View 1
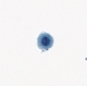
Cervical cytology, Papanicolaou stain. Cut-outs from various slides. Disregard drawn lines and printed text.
Parabasal cell(s). Category: normal cellular component.
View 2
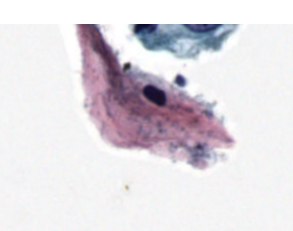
This shows superficial squamous cell(s).
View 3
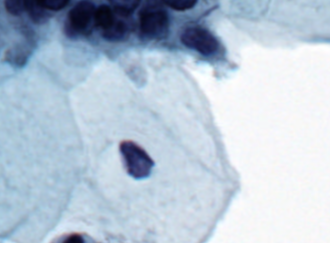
The finding here is intermediate squamous cell(s).